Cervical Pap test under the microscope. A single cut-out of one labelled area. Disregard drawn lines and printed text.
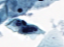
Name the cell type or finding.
ASC-H.